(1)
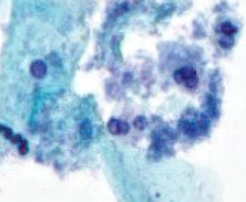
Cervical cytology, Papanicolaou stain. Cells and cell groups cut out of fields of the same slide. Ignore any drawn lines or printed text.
Read as Gardnerella vaginalis (shift in flora suggestive of bacterial vaginosis).
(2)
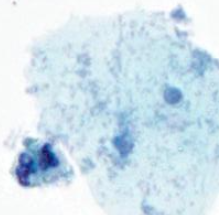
Interpretation: Gardnerella vaginalis (shift in flora suggestive of bacterial vaginosis).
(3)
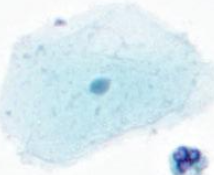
Read as superficial squamous cell(s).
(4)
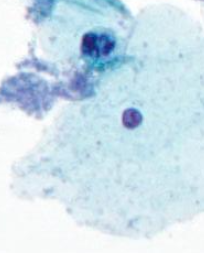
This shows superficial squamous cell(s).
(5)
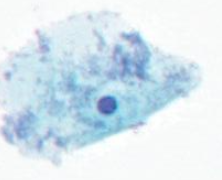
Read as Gardnerella vaginalis (shift in flora suggestive of bacterial vaginosis).
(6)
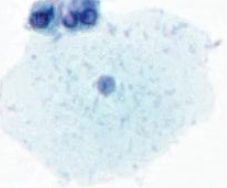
The finding here is superficial squamous cell(s).